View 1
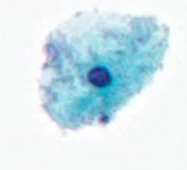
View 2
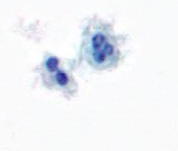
Pap test, light microscopy.
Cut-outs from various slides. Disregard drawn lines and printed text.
View 1: intermediate squamous cell(s)
View 2: polymorphonuclear neutrophil(s)